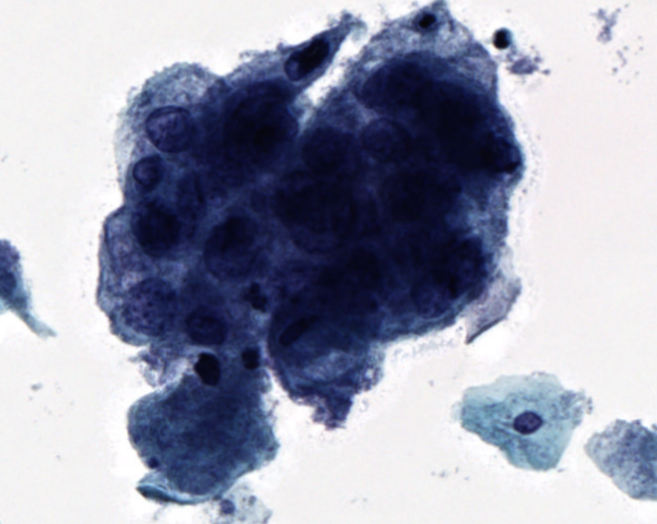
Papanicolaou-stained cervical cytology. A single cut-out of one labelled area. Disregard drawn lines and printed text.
This shows high-grade squamous intraepithelial lesion (HSIL).